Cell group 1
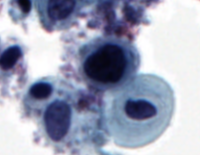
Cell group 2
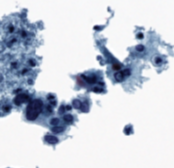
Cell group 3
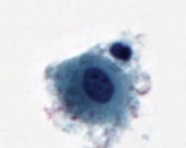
Papanicolaou-stained cervical cytology.
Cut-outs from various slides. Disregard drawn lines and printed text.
Cell group 1: high-grade squamous intraepithelial lesion (HSIL)
Cell group 2: high-grade squamous intraepithelial lesion (HSIL)
Cell group 3: squamous metaplasia